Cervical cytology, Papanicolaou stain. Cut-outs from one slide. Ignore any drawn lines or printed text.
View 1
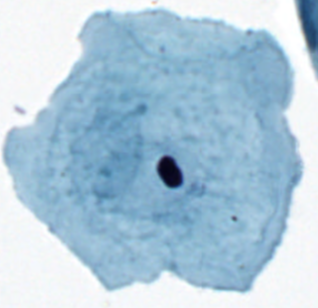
Interpretation: superficial squamous cell(s).
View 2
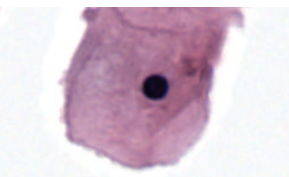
Superficial squamous cell(s). Category: normal cellular component.
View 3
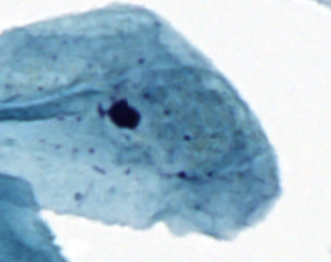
Seen here: superficial squamous cell(s) (category: normal cellular component).
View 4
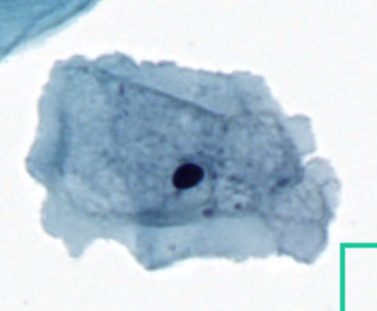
This shows superficial squamous cell(s).
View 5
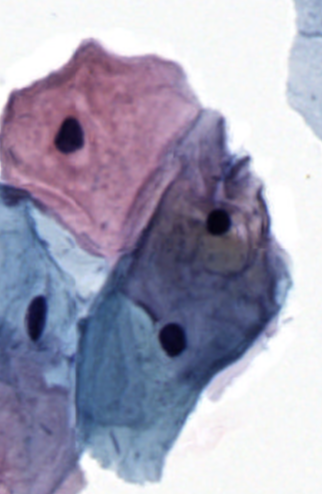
This shows superficial squamous cell(s).
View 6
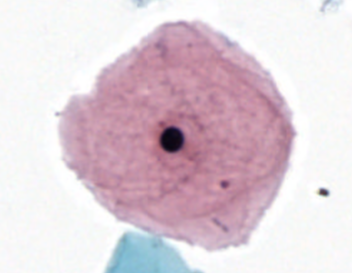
Seen here: superficial squamous cell(s) (category: normal cellular component).
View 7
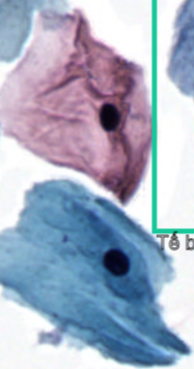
This shows superficial squamous cell(s).
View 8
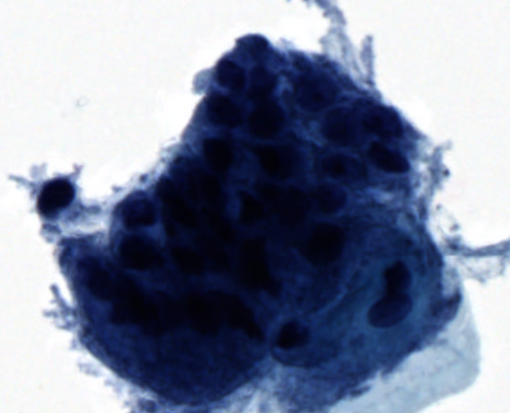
Interpretation: endocervical cell(s).